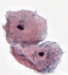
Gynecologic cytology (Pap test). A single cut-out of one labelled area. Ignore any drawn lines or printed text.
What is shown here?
Superficial squamous cell(s). Category: normal cellular component.